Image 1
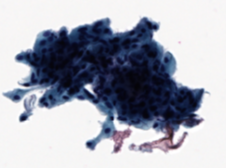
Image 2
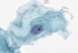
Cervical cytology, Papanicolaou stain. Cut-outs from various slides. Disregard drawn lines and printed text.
Image 1: squamous metaplasia
Image 2: intermediate squamous cell(s)